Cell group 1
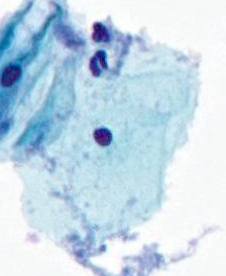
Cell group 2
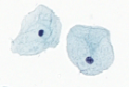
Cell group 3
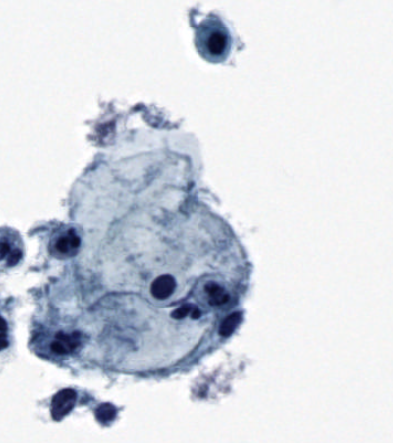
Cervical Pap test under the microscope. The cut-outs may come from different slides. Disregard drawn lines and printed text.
{"cell_group_1": "superficial squamous cell(s)", "cell_group_2": "intermediate squamous cell(s)", "cell_group_3": "Gardnerella vaginalis"}